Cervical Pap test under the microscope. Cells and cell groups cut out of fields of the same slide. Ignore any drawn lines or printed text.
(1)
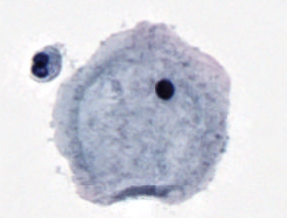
The finding here is superficial squamous cell(s).
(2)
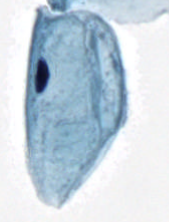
Superficial squamous cell(s).
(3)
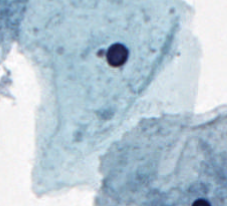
The finding here is superficial squamous cell(s).
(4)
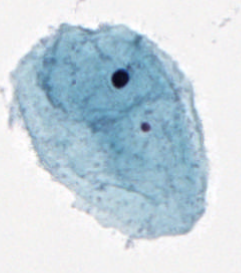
The finding here is superficial squamous cell(s).
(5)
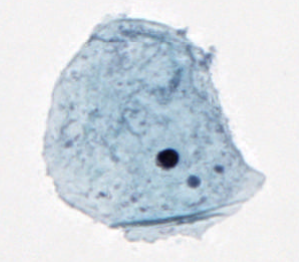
Superficial squamous cell(s). Category: normal cellular component.
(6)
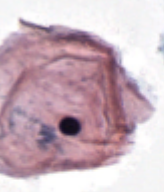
This shows superficial squamous cell(s).
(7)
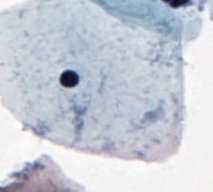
Superficial squamous cell(s).
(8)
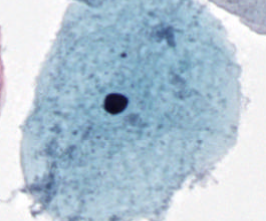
This shows superficial squamous cell(s).